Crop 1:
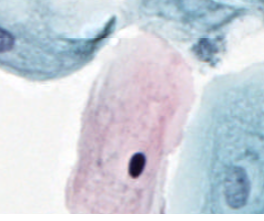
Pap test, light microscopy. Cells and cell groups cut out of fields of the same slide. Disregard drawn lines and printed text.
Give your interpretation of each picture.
Read as superficial squamous cell(s).
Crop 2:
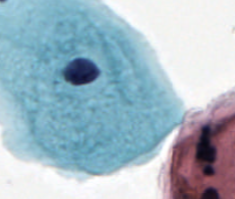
Read as intermediate squamous cell(s).
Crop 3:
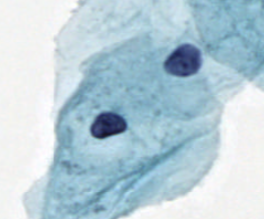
Seen here: intermediate squamous cell(s) (category: normal cellular component).
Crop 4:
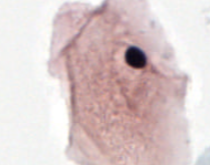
Read as superficial squamous cell(s).